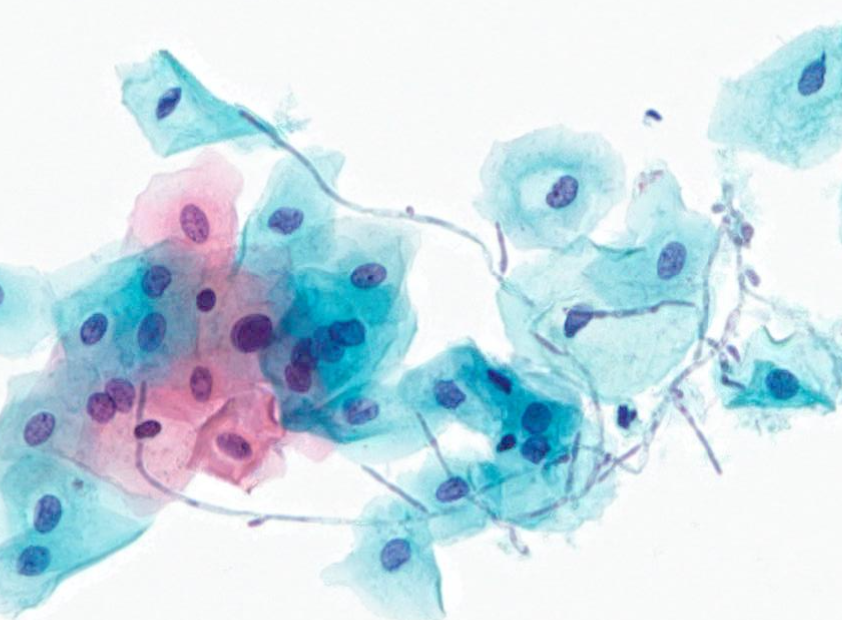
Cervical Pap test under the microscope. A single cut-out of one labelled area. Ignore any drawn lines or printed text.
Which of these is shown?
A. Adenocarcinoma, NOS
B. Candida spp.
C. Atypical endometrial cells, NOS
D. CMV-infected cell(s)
B. Candida spp.